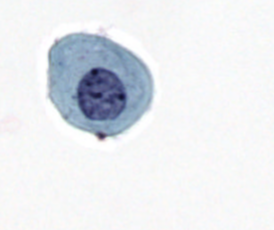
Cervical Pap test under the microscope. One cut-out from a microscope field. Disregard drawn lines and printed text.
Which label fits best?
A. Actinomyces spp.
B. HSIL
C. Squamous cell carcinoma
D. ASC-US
D. ASC-US